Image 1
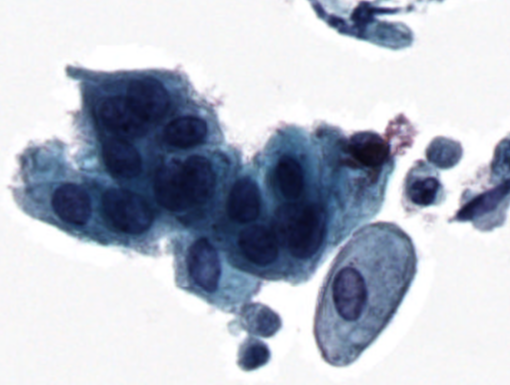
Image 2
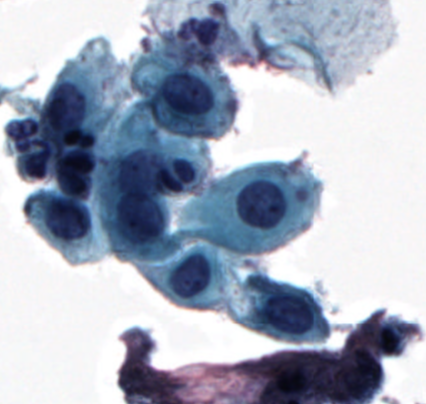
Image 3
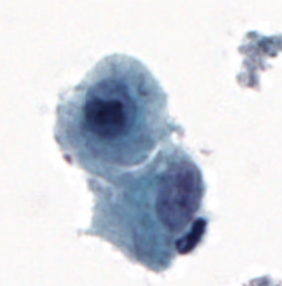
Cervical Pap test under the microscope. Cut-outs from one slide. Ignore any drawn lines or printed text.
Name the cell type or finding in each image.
Image 1: squamous metaplasia
Image 2: squamous metaplasia
Image 3: squamous metaplasia